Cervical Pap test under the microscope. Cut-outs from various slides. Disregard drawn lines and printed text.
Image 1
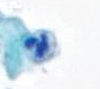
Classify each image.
Interpretation: polymorphonuclear neutrophil(s).
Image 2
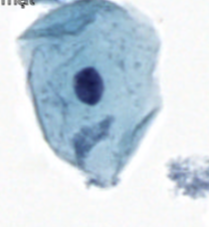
Intermediate squamous cell(s).
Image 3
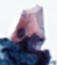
Keratotic change.
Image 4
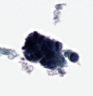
This shows high-grade squamous intraepithelial lesion (HSIL).
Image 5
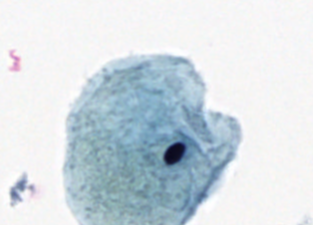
The finding here is superficial squamous cell(s).
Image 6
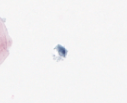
Seen here: Trichomonas vaginalis (category: organism).
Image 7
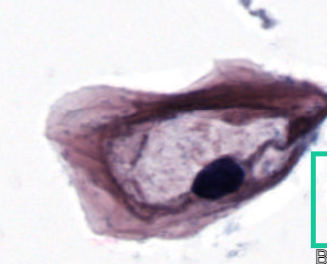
Interpretation: LSIL.
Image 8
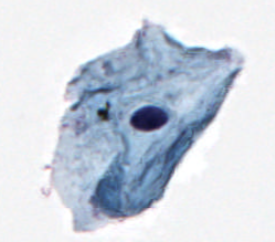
Interpretation: intermediate squamous cell(s).